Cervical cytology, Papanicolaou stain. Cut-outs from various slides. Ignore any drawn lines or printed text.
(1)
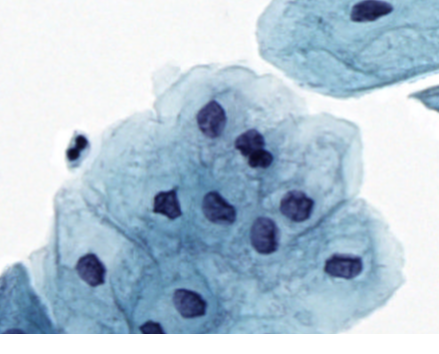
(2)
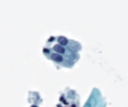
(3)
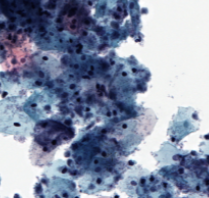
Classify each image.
Image 1: intermediate squamous cell(s)
Image 2: endocervical glandular cell(s)
Image 3: Gardnerella vaginalis